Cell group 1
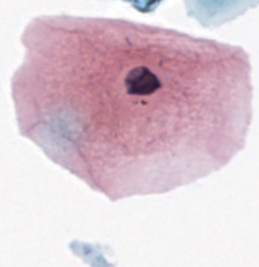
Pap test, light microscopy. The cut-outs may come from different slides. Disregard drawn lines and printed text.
{"finding": "superficial squamous cell(s)", "category": "normal cellular component"}
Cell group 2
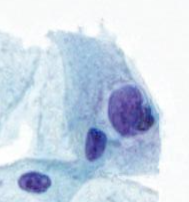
{"finding": "LSIL", "category": "epithelial cell abnormality, squamous"}
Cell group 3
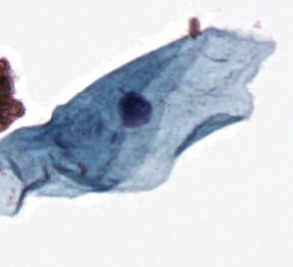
{"finding": "intermediate squamous cell(s)", "category": "normal cellular component"}
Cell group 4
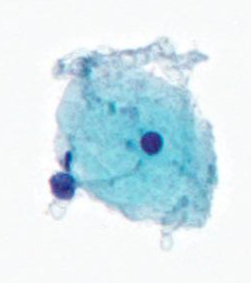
{"finding": "superficial squamous cell(s)", "category": "normal cellular component"}
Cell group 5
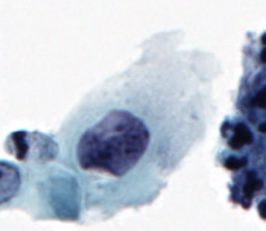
{"finding": "LSIL", "category": "epithelial cell abnormality, squamous"}
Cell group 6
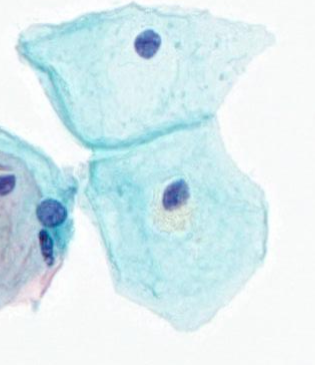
{"finding": "intermediate squamous cell(s)", "category": "normal cellular component"}